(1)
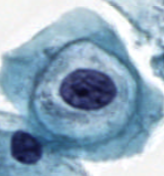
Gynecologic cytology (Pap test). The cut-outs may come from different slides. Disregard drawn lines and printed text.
{"finding": "LSIL", "category": "epithelial cell abnormality, squamous"}
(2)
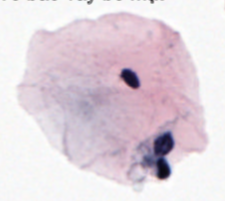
{"finding": "superficial squamous cell(s)", "category": "normal cellular component"}
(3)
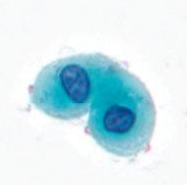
{"finding": "squamous metaplasia", "category": "non-neoplastic finding"}
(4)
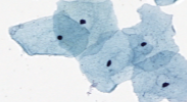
{"finding": "superficial squamous cell(s)", "category": "normal cellular component"}
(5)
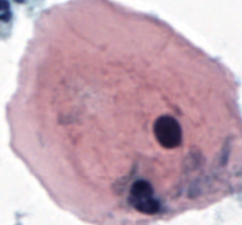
{"finding": "superficial squamous cell(s)", "category": "normal cellular component"}
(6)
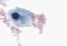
{"finding": "squamous metaplasia", "category": "non-neoplastic finding"}